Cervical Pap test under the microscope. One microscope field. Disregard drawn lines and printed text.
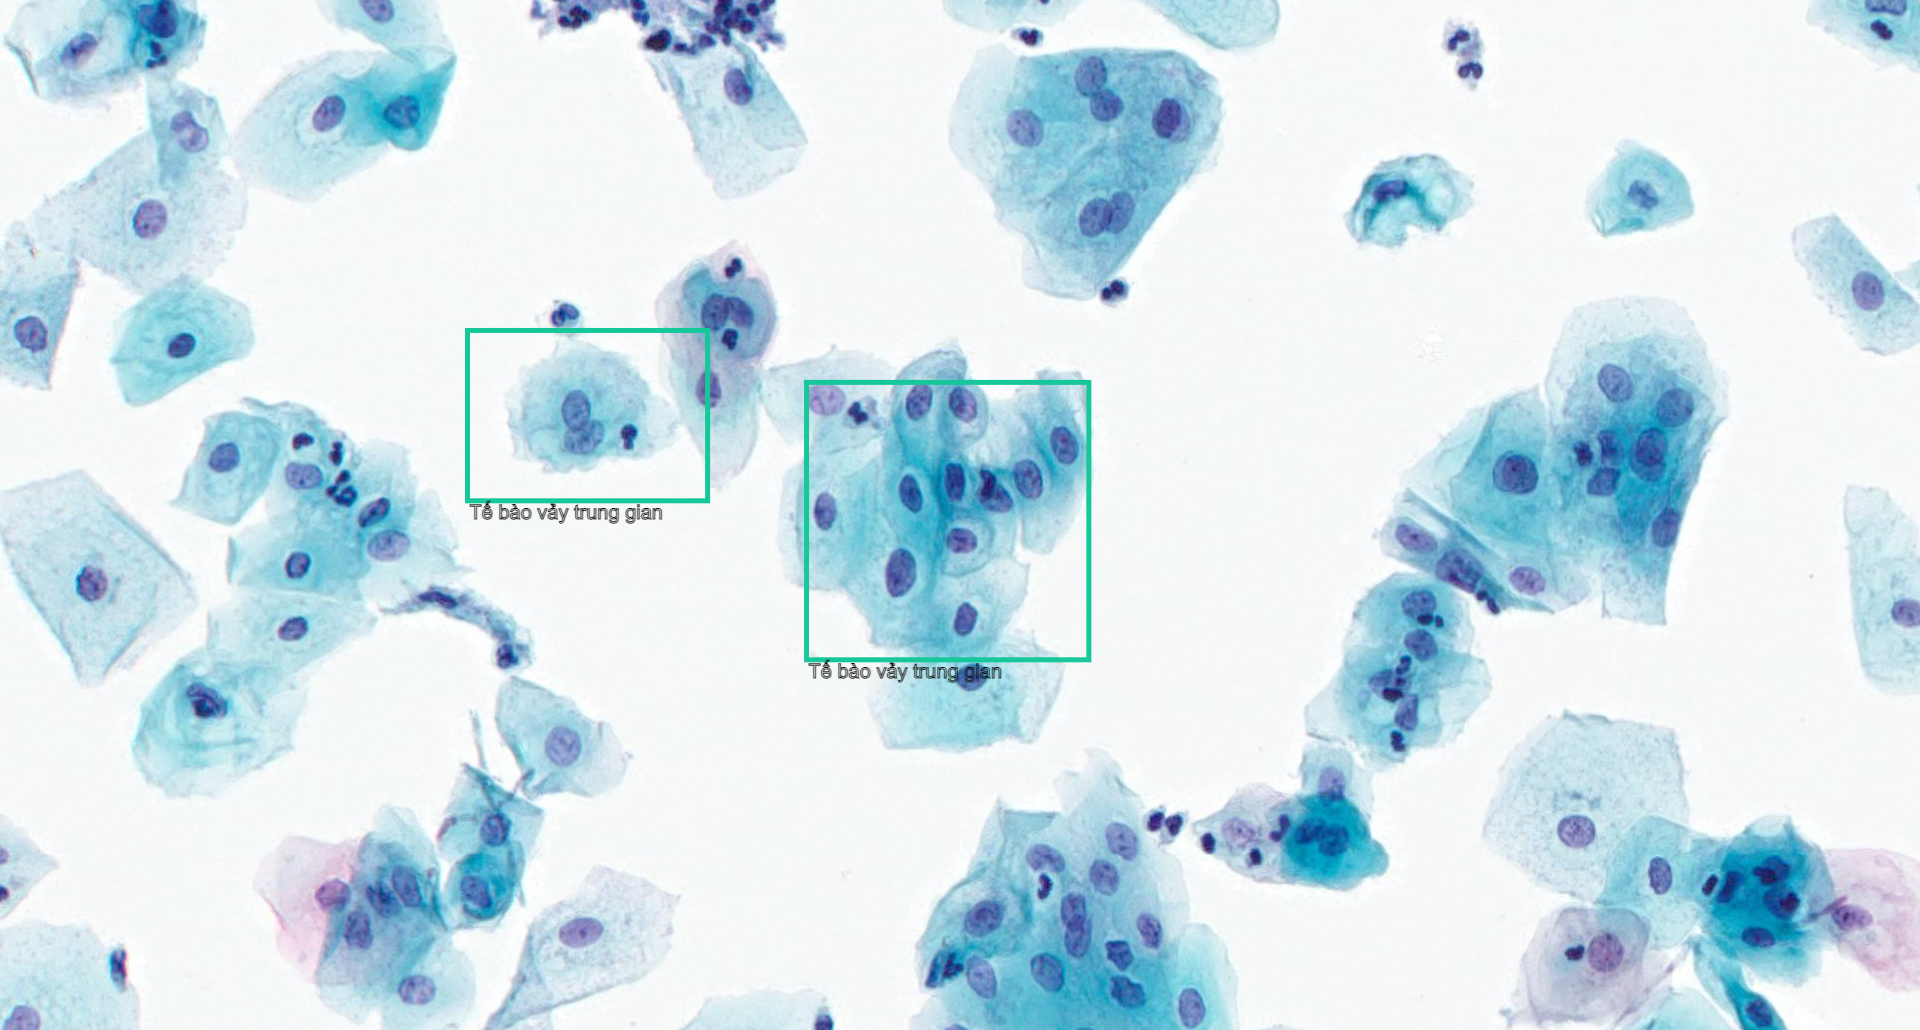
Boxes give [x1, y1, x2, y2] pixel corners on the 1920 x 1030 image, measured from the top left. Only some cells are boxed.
Candida spp. at [328, 663, 594, 1005]
Candida spp. at [380, 684, 625, 968]
Intermediate squamous cell(s) at [468, 330, 708, 501]
Intermediate squamous cell(s) at [807, 382, 1089, 660]
Intermediate squamous cell(s) at [977, 45, 1220, 279]
Intermediate squamous cell(s) at [1433, 400, 1691, 621]